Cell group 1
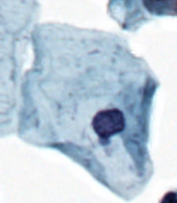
Cervical cytology, Papanicolaou stain.
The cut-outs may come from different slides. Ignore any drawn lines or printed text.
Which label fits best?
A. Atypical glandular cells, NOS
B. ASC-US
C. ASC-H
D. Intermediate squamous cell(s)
D. Intermediate squamous cell(s)
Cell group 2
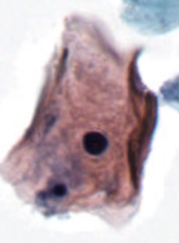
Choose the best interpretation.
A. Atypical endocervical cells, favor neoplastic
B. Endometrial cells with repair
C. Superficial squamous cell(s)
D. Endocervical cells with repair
C. Superficial squamous cell(s)
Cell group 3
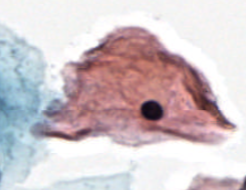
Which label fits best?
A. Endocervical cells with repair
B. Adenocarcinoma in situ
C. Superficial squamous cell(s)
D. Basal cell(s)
C. Superficial squamous cell(s)